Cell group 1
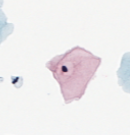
Gynecologic cytology (Pap test).
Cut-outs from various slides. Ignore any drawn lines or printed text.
Seen here: superficial squamous cell(s) (category: normal cellular component).
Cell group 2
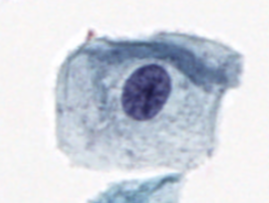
Atypical squamous cells of undetermined significance (ASC-US).